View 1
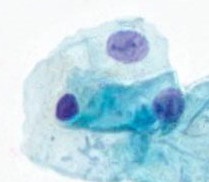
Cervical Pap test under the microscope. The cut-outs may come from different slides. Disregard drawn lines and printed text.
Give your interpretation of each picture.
Interpretation: intermediate squamous cell(s).
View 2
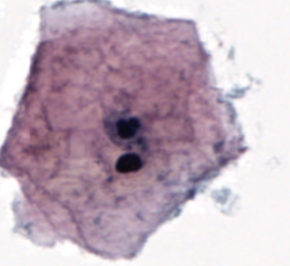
Interpretation: superficial squamous cell(s).
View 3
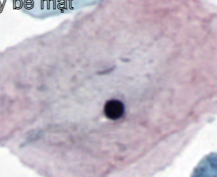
The finding here is superficial squamous cell(s).
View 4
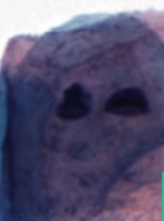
Read as superficial squamous cell(s).
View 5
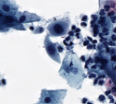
Read as squamous metaplasia.